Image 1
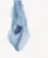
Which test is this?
Cervical cytology, Papanicolaou stain.
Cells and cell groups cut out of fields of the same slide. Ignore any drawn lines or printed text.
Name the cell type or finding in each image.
Intermediate squamous cell(s). Category: normal cellular component.
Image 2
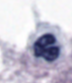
This shows polymorphonuclear neutrophil(s).
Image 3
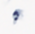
Read as polymorphonuclear neutrophil(s).
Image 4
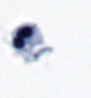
This shows polymorphonuclear neutrophil(s).
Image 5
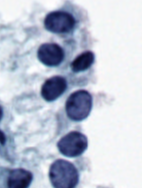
Endocervical glandular cell(s).
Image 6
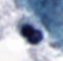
The finding here is polymorphonuclear neutrophil(s).
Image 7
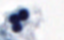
Read as polymorphonuclear neutrophil(s).
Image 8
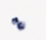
Read as polymorphonuclear neutrophil(s).